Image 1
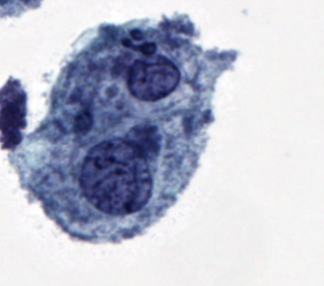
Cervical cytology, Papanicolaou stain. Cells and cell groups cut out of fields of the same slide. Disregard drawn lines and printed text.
{"finding": "LSIL", "category": "epithelial cell abnormality, squamous"}
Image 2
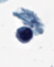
{"finding": "ASC-H", "category": "epithelial cell abnormality, squamous"}